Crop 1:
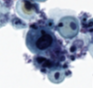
Gynecologic cytology (Pap test).
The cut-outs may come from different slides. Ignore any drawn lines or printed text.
Finding: HSIL
Category: epithelial cell abnormality, squamous
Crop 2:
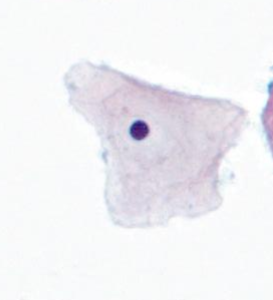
Finding: superficial squamous cell(s)
Category: normal cellular component
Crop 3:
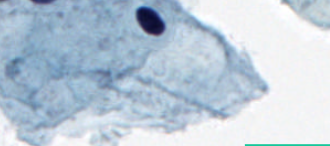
Finding: superficial squamous cell(s)
Category: normal cellular component
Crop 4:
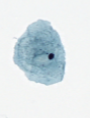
Finding: intermediate squamous cell(s)
Category: normal cellular component
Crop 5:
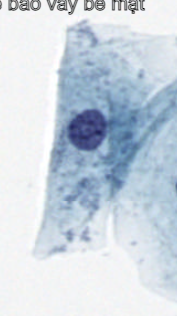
Finding: intermediate squamous cell(s)
Category: normal cellular component
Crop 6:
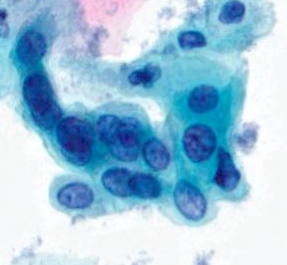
Finding: squamous metaplasia
Category: non-neoplastic finding
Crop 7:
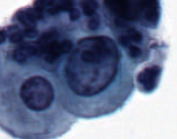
Finding: HSIL
Category: epithelial cell abnormality, squamous
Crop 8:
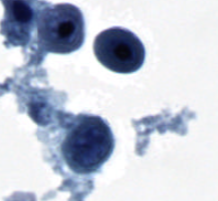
Finding: basal cell(s)
Category: normal cellular component